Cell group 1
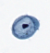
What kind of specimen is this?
Gynecologic cytology (Pap test).
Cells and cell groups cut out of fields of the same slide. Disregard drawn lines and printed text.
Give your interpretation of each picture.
Read as parabasal cell(s).
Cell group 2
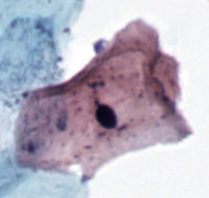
Seen here: superficial squamous cell(s) (category: normal cellular component).
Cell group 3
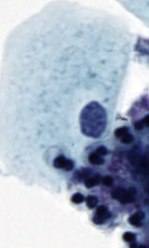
Read as intermediate squamous cell(s).
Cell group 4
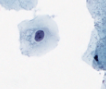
Read as squamous cell(s) with a perinuclear halo.
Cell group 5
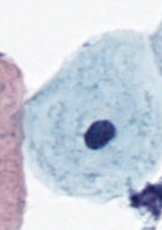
Intermediate squamous cell(s).
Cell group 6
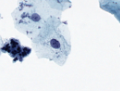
Read as intermediate squamous cell(s).
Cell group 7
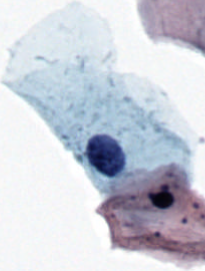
Intermediate squamous cell(s).
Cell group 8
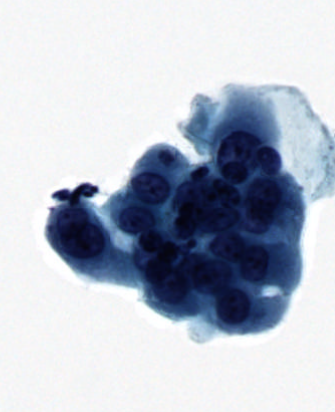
Squamous metaplasia.